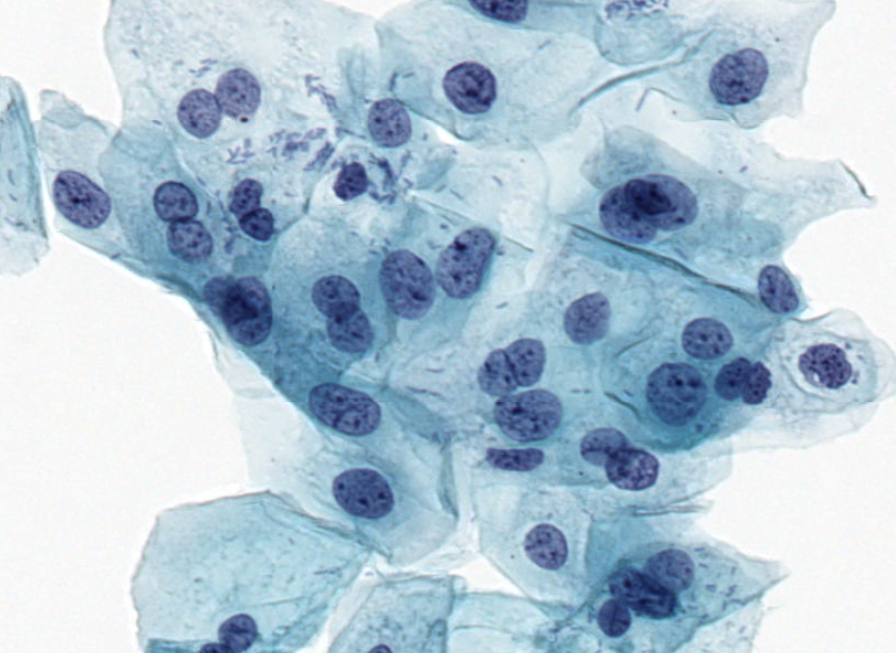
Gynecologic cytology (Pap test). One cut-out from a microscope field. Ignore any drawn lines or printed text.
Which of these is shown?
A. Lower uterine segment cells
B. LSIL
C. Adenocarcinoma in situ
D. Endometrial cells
B. LSIL